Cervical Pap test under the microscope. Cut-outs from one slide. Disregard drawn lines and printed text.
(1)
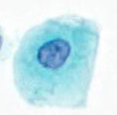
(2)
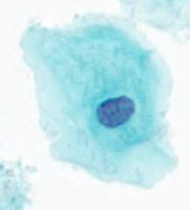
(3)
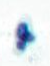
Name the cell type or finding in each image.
Image 1: parabasal cell(s)
Image 2: intermediate squamous cell(s)
Image 3: neutrophil(s)